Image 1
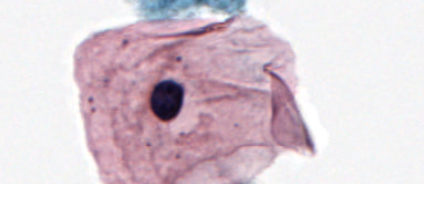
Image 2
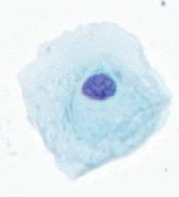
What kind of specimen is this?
Papanicolaou-stained cervical cytology.
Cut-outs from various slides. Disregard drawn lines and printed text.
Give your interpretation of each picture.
Image 1: superficial squamous cell(s)
Image 2: intermediate squamous cell(s)